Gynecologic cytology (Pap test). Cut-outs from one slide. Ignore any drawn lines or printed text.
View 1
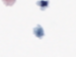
{"finding": "Trichomonas vaginalis", "category": "organism"}
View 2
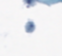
{"finding": "Trichomonas vaginalis", "category": "organism"}
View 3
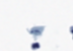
{"finding": "Trichomonas vaginalis", "category": "organism"}
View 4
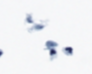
{"finding": "Trichomonas vaginalis", "category": "organism"}
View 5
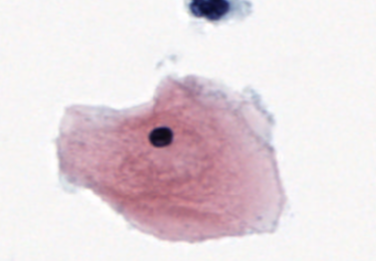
{"finding": "superficial squamous cell(s)", "category": "normal cellular component"}
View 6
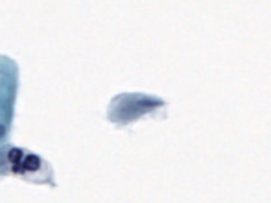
{"finding": "Trichomonas vaginalis", "category": "organism"}
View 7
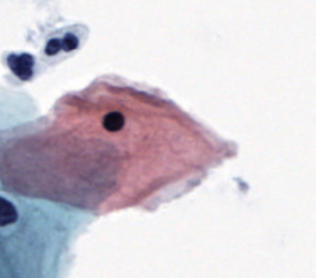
{"finding": "superficial squamous cell(s)", "category": "normal cellular component"}
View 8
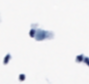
{"finding": "Trichomonas vaginalis", "category": "organism"}